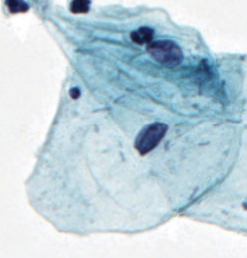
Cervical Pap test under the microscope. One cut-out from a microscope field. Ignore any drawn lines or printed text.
Intermediate squamous cell(s). Category: normal cellular component.